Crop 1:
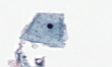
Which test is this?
Pap test, light microscopy.
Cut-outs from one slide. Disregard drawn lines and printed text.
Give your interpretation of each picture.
Superficial squamous cell(s). Category: normal cellular component.
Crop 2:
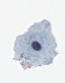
This shows intermediate squamous cell(s).
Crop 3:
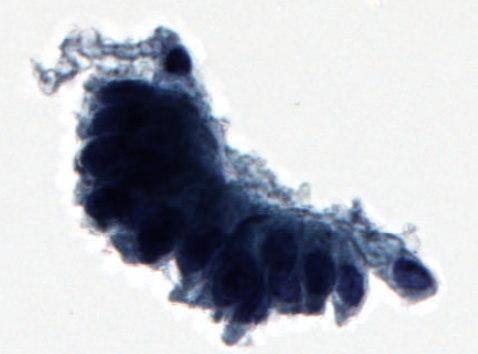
This shows atypical glandular cells, NOS.
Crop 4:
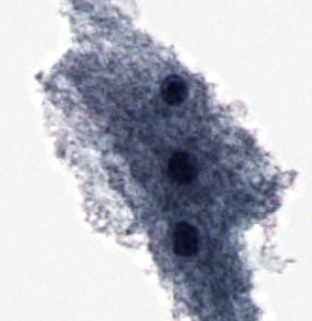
Interpretation: shift in flora suggestive of bacterial vaginosis.
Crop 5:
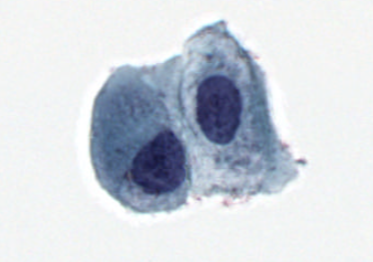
This shows ASC-H.
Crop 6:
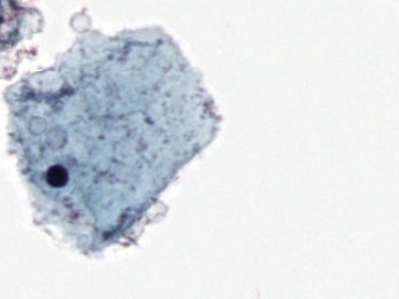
This shows superficial squamous cell(s).
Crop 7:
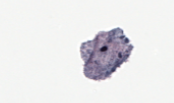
Seen here: superficial squamous cell(s) (category: normal cellular component).
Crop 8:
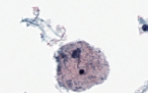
Seen here: superficial squamous cell(s) (category: normal cellular component).